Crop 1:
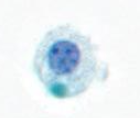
Gynecologic cytology (Pap test).
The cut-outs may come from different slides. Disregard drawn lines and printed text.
Finding: squamous metaplasia
Category: non-neoplastic finding
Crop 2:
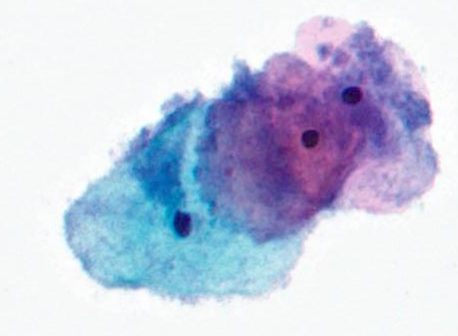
Finding: Gardnerella vaginalis
Category: organism
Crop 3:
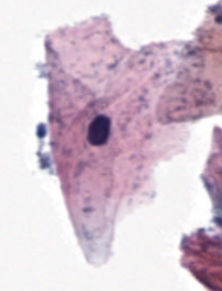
Finding: superficial squamous cell(s)
Category: normal cellular component
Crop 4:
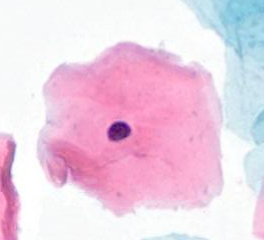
Finding: superficial squamous cell(s)
Category: normal cellular component
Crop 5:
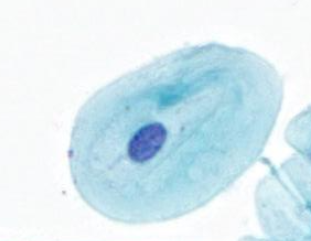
Finding: intermediate squamous cell(s)
Category: normal cellular component